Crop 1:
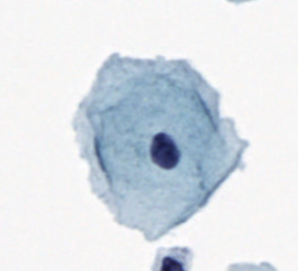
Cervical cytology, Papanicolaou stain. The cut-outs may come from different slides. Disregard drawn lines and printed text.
{"finding": "intermediate squamous cell(s)", "category": "normal cellular component"}
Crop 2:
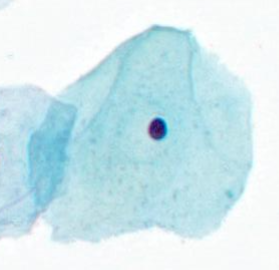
{"finding": "superficial squamous cell(s)", "category": "normal cellular component"}
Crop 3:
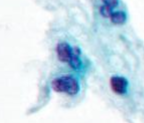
{"finding": "neutrophil(s)"}
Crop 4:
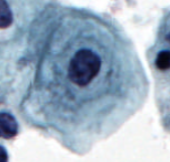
{"finding": "parabasal cell(s)", "category": "normal cellular component"}
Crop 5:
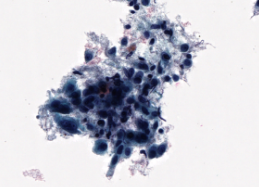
{"finding": "ASC-H", "category": "epithelial cell abnormality, squamous"}